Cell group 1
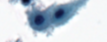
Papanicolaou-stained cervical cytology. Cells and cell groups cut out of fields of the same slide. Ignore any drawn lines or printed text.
Finding: squamous metaplasia
Category: non-neoplastic finding
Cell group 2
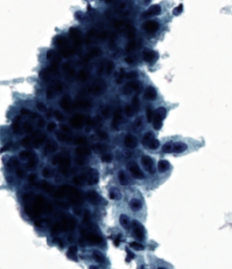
Finding: atypical endocervical cells, NOS
Category: epithelial cell abnormality, glandular